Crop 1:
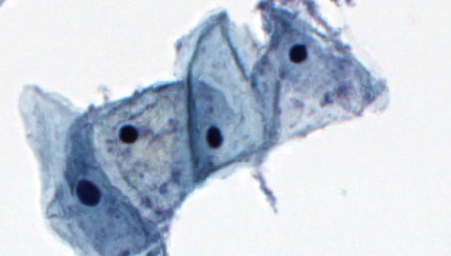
Gynecologic cytology (Pap test).
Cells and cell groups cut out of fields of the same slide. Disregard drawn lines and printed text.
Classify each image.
Seen here: shift in flora suggestive of bacterial vaginosis (category: organism).
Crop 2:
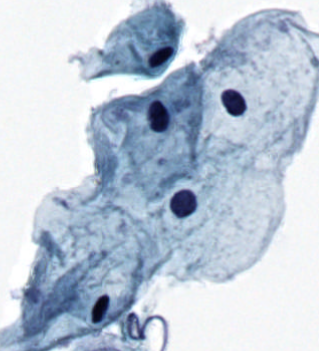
This shows intermediate squamous cell(s).
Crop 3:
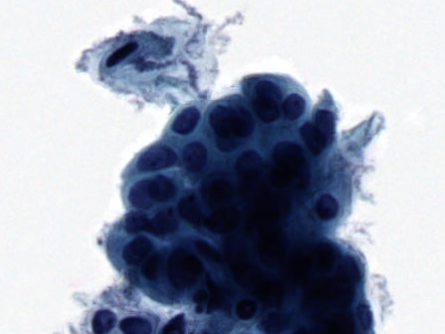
Read as squamous metaplasia.
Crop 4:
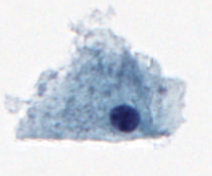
Intermediate squamous cell(s). Category: normal cellular component.
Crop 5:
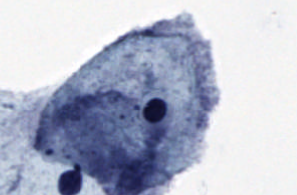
Seen here: shift in flora suggestive of bacterial vaginosis (category: organism).